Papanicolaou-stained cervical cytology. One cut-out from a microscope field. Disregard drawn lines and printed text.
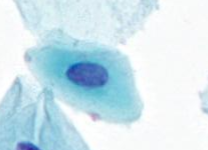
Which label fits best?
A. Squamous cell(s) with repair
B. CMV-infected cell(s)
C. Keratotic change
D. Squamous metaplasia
D. Squamous metaplasia